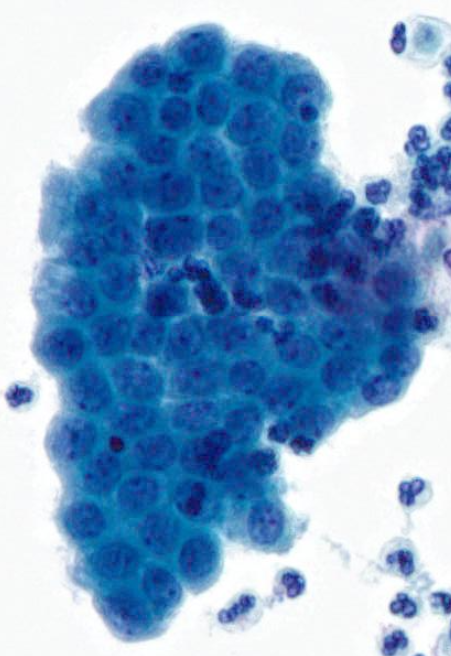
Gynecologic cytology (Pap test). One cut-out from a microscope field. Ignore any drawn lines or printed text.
The finding here is endocervical cell(s).